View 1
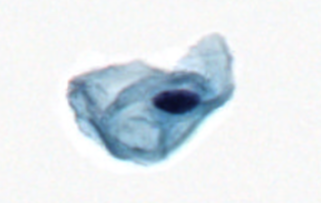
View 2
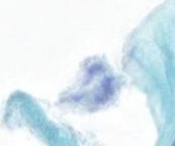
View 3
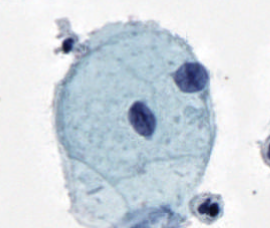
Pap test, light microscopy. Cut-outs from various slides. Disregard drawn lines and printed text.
{"view_1": "superficial squamous cell(s)", "view_2": "Trichomonas vaginalis", "view_3": "intermediate squamous cell(s)"}